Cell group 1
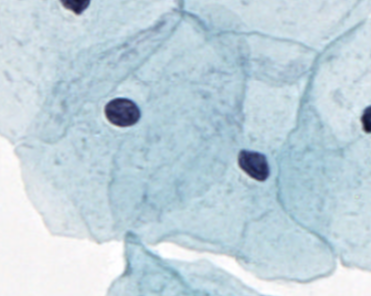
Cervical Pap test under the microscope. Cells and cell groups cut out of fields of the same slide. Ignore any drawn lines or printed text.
Finding: intermediate squamous cell(s)
Category: normal cellular component
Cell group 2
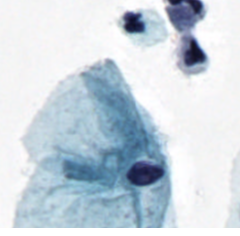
Finding: intermediate squamous cell(s)
Category: normal cellular component
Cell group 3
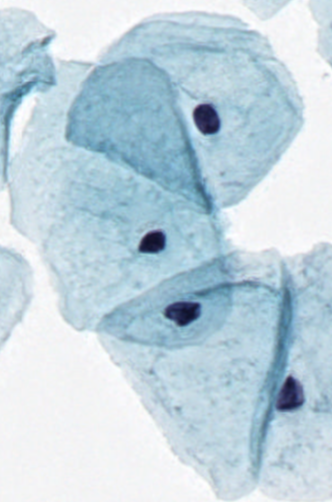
Finding: superficial squamous cell(s)
Category: normal cellular component
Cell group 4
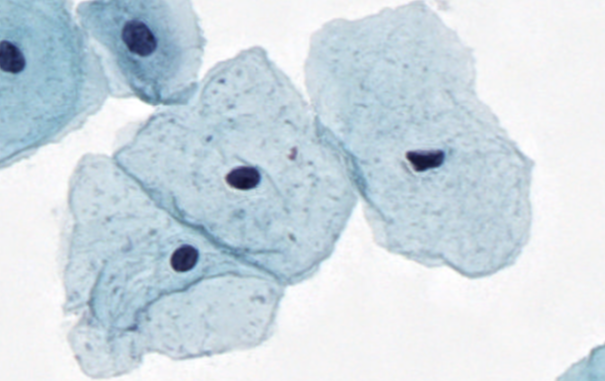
Finding: superficial squamous cell(s)
Category: normal cellular component